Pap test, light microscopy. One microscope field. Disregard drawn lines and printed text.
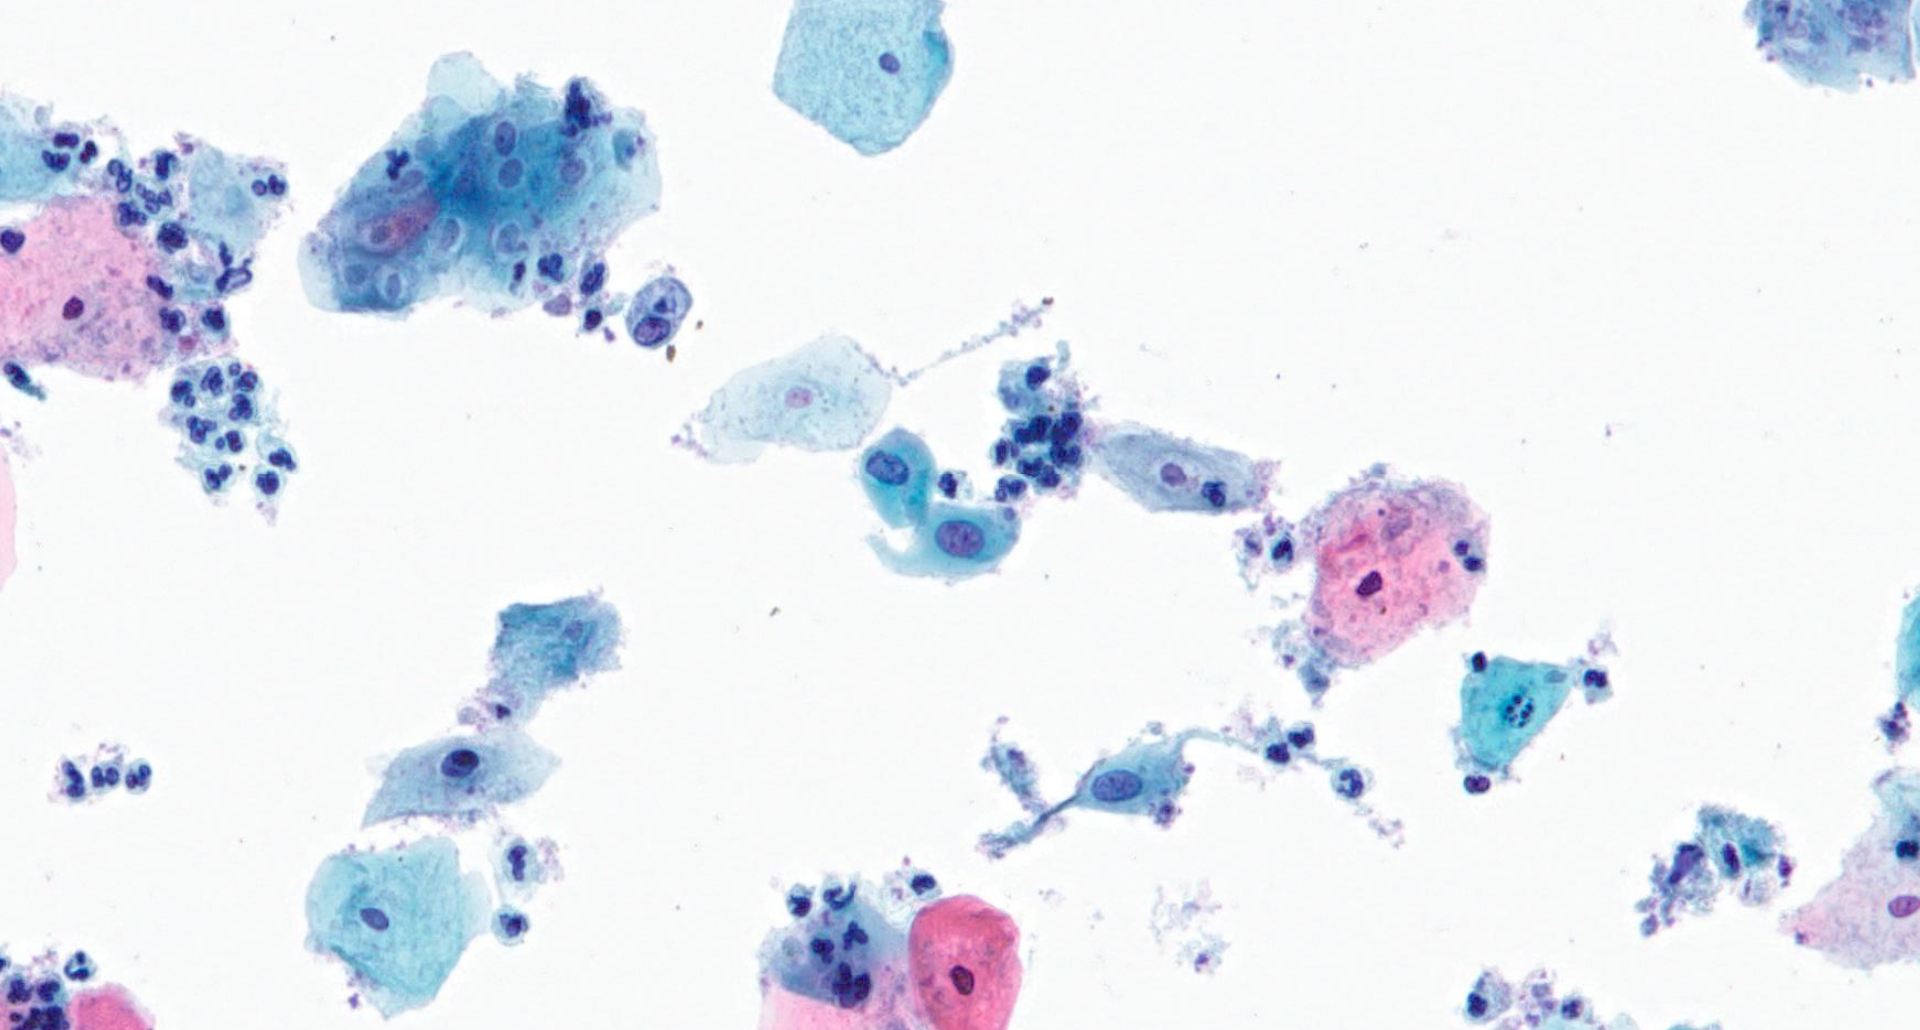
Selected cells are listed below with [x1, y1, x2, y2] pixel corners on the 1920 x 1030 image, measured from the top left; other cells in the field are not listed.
Trichomonas vaginalis at [284, 44, 668, 340]
ASC-H at [825, 404, 1053, 599]
ASC-H at [1043, 720, 1217, 847]